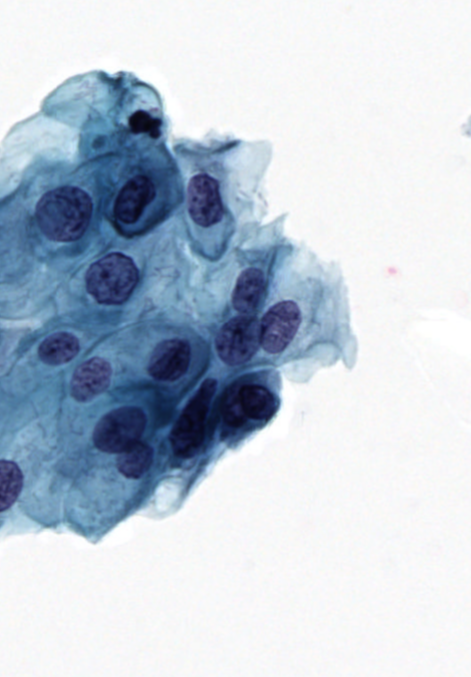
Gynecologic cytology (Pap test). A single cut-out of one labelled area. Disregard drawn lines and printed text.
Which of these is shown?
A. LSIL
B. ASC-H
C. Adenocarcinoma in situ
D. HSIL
A. LSIL